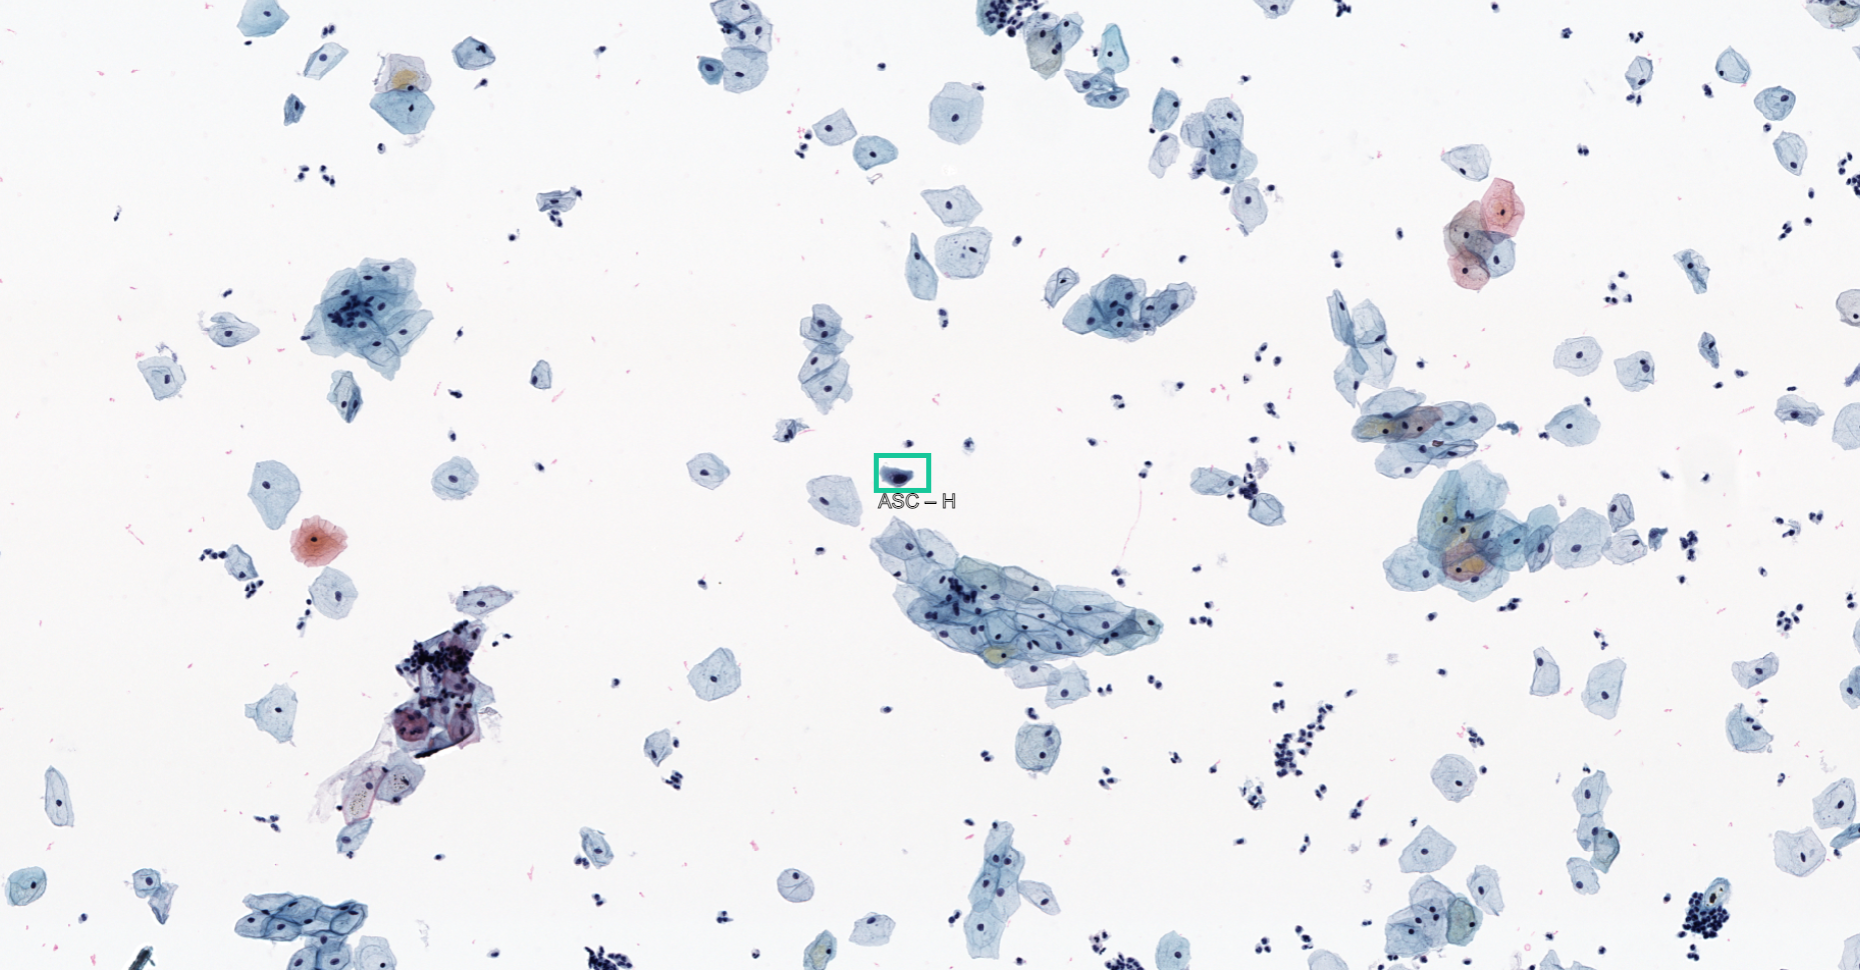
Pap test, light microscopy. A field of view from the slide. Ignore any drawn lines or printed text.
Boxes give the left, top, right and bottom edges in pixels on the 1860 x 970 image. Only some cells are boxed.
1. ASC-H: left=876, top=455, right=929, bottom=490